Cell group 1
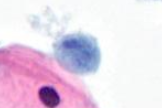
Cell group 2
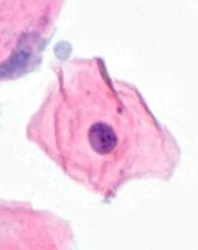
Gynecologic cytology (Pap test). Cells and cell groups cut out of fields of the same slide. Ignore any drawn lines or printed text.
{"cell_group_1": "Trichomonas vaginalis", "cell_group_2": "intermediate squamous cell(s)"}